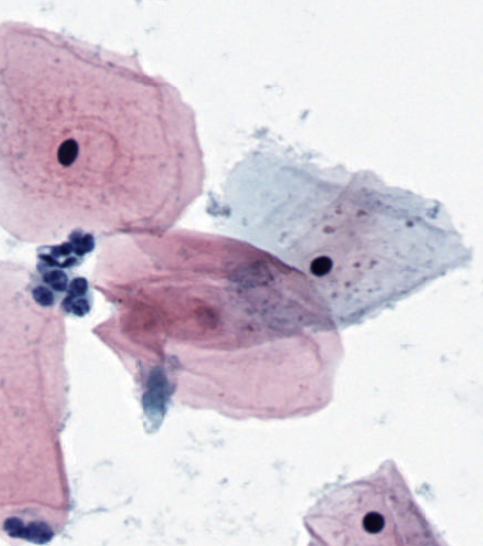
Cervical Pap test under the microscope.
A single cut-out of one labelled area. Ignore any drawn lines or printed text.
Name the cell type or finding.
Read as superficial squamous cell(s).